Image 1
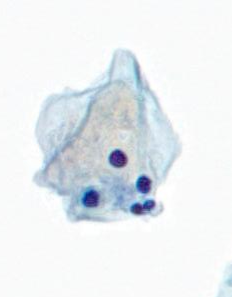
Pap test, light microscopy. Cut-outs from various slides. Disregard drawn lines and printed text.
The finding here is superficial squamous cell(s).
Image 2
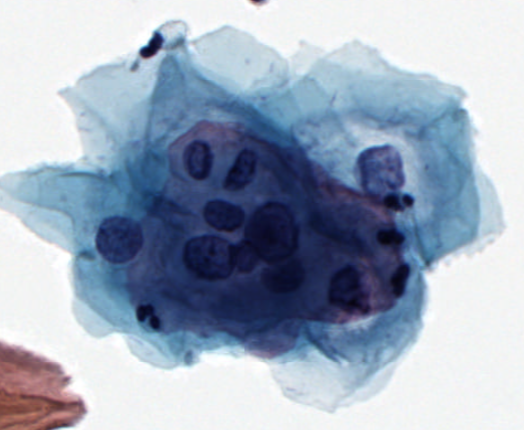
Interpretation: low-grade squamous intraepithelial lesion (LSIL).
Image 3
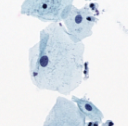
Read as intermediate squamous cell(s).
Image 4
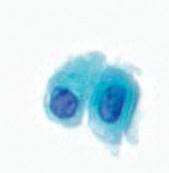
Interpretation: squamous metaplasia.
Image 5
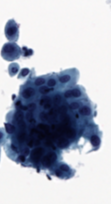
Seen here: parabasal cell(s) (category: normal cellular component).
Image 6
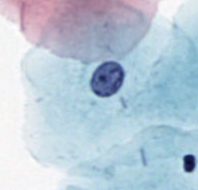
Seen here: intermediate squamous cell(s) (category: normal cellular component).